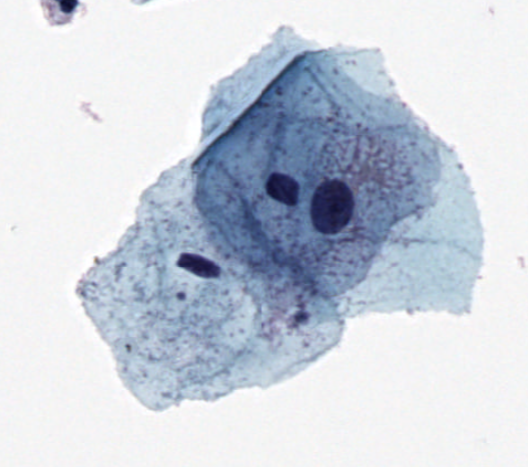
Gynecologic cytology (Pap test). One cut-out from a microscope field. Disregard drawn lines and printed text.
Finding: intermediate squamous cell(s)
Category: normal cellular component